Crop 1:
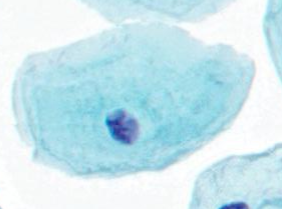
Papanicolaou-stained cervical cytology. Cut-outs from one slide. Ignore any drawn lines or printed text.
Intermediate squamous cell(s). Category: normal cellular component.
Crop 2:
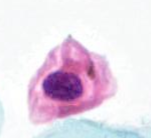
Low-grade squamous intraepithelial lesion (LSIL). Category: epithelial cell abnormality, squamous.
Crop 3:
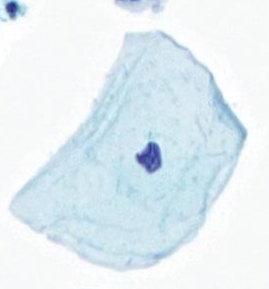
The finding here is superficial squamous cell(s).
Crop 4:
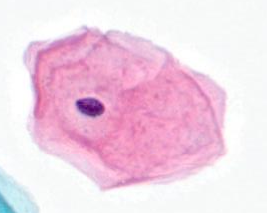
Superficial squamous cell(s). Category: normal cellular component.
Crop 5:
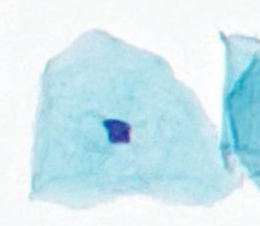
Read as superficial squamous cell(s).